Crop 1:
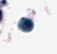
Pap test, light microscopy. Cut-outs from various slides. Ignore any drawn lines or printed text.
Read as parabasal cell(s).
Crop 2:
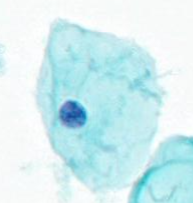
Read as intermediate squamous cell(s).
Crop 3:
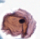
This shows superficial squamous cell(s).
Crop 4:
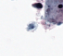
This shows Trichomonas vaginalis.
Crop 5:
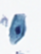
Seen here: parabasal cell(s) (category: normal cellular component).